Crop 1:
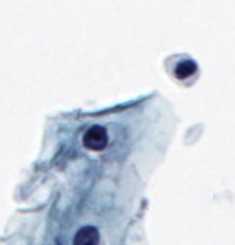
Cervical Pap test under the microscope.
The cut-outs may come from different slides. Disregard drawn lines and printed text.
This shows superficial squamous cell(s).
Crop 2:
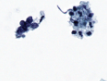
Polymorphonuclear neutrophil(s).
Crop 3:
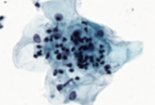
This shows polymorphonuclear neutrophil(s).
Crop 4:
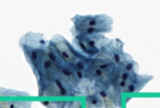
ASC-US. Category: epithelial cell abnormality, squamous.